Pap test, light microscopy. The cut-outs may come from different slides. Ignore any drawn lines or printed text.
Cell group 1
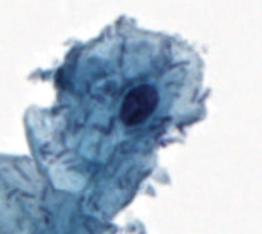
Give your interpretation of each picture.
Intermediate squamous cell(s).
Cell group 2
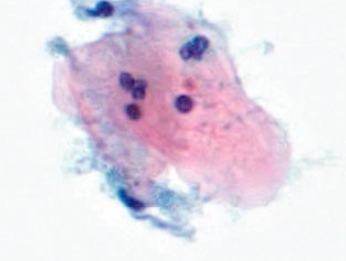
Superficial squamous cell(s).
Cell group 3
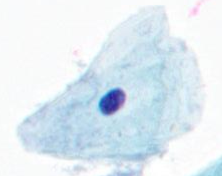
This shows intermediate squamous cell(s).
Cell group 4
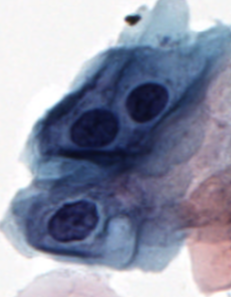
Read as LSIL.
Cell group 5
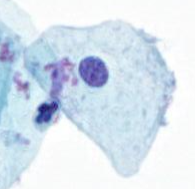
This shows intermediate squamous cell(s).